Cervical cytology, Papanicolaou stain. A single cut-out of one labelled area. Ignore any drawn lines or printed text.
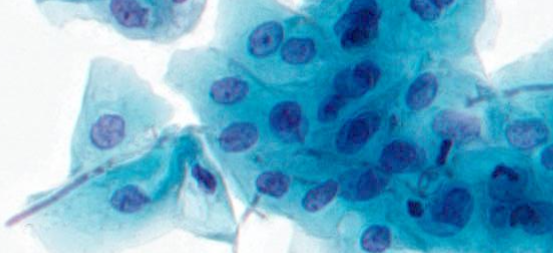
Interpretation: Candida spp.